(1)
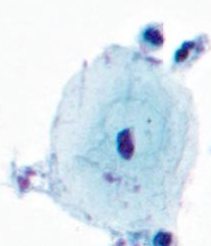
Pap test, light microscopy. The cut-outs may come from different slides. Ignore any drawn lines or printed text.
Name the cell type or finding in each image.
This shows superficial squamous cell(s).
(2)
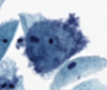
Gardnerella vaginalis.
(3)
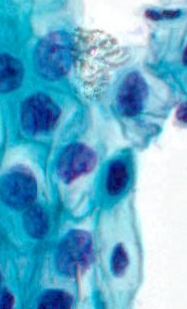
The finding here is LSIL.
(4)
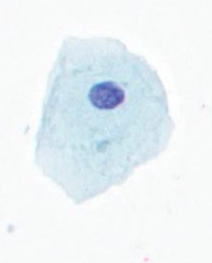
The finding here is intermediate squamous cell(s).
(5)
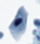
Seen here: atypical squamous cells of undetermined significance (ASC-US) (category: epithelial cell abnormality, squamous).
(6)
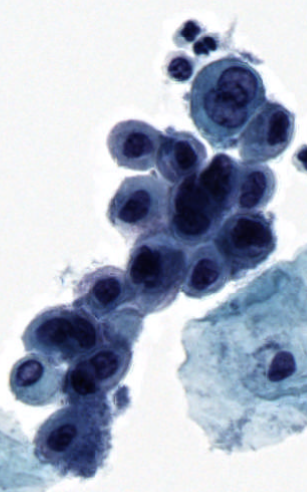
Read as high-grade squamous intraepithelial lesion (HSIL).
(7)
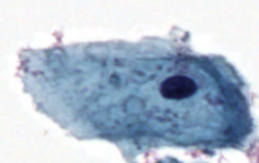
Interpretation: intermediate squamous cell(s).
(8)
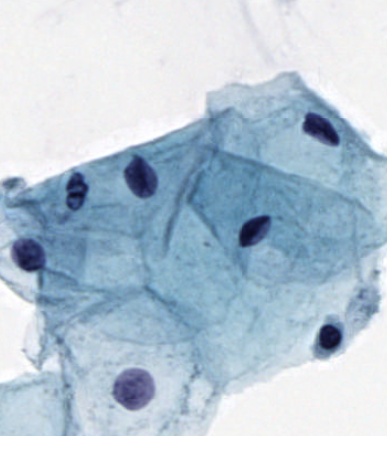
The finding here is intermediate squamous cell(s).